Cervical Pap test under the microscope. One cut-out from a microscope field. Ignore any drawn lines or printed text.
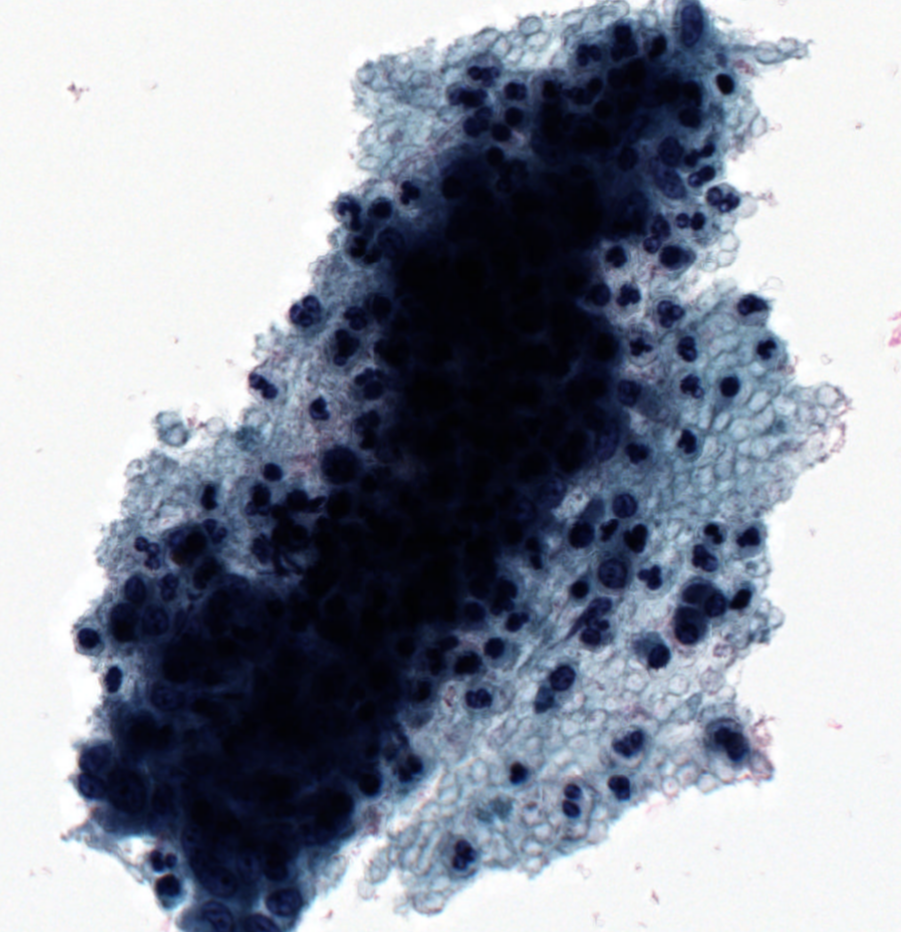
The finding here is polymorphonuclear neutrophil(s).